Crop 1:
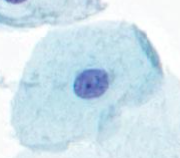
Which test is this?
Pap test, light microscopy.
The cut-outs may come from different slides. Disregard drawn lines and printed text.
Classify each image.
Intermediate squamous cell(s).
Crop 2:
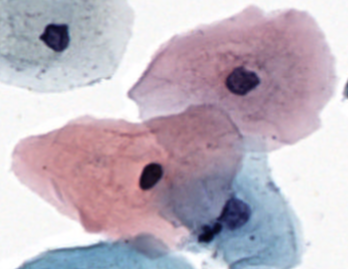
Superficial squamous cell(s).
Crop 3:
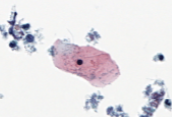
Superficial squamous cell(s).